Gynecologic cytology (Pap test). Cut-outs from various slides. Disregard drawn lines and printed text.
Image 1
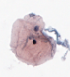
The finding here is superficial squamous cell(s).
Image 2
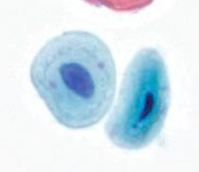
Seen here: squamous metaplasia (category: non-neoplastic finding).
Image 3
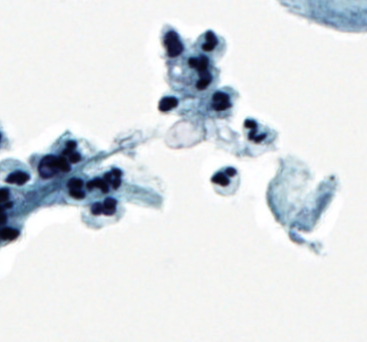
Interpretation: neutrophil(s).
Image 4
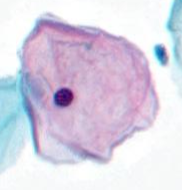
Superficial squamous cell(s).
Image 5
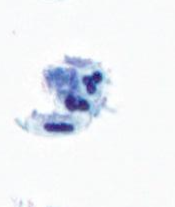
Neutrophil(s).